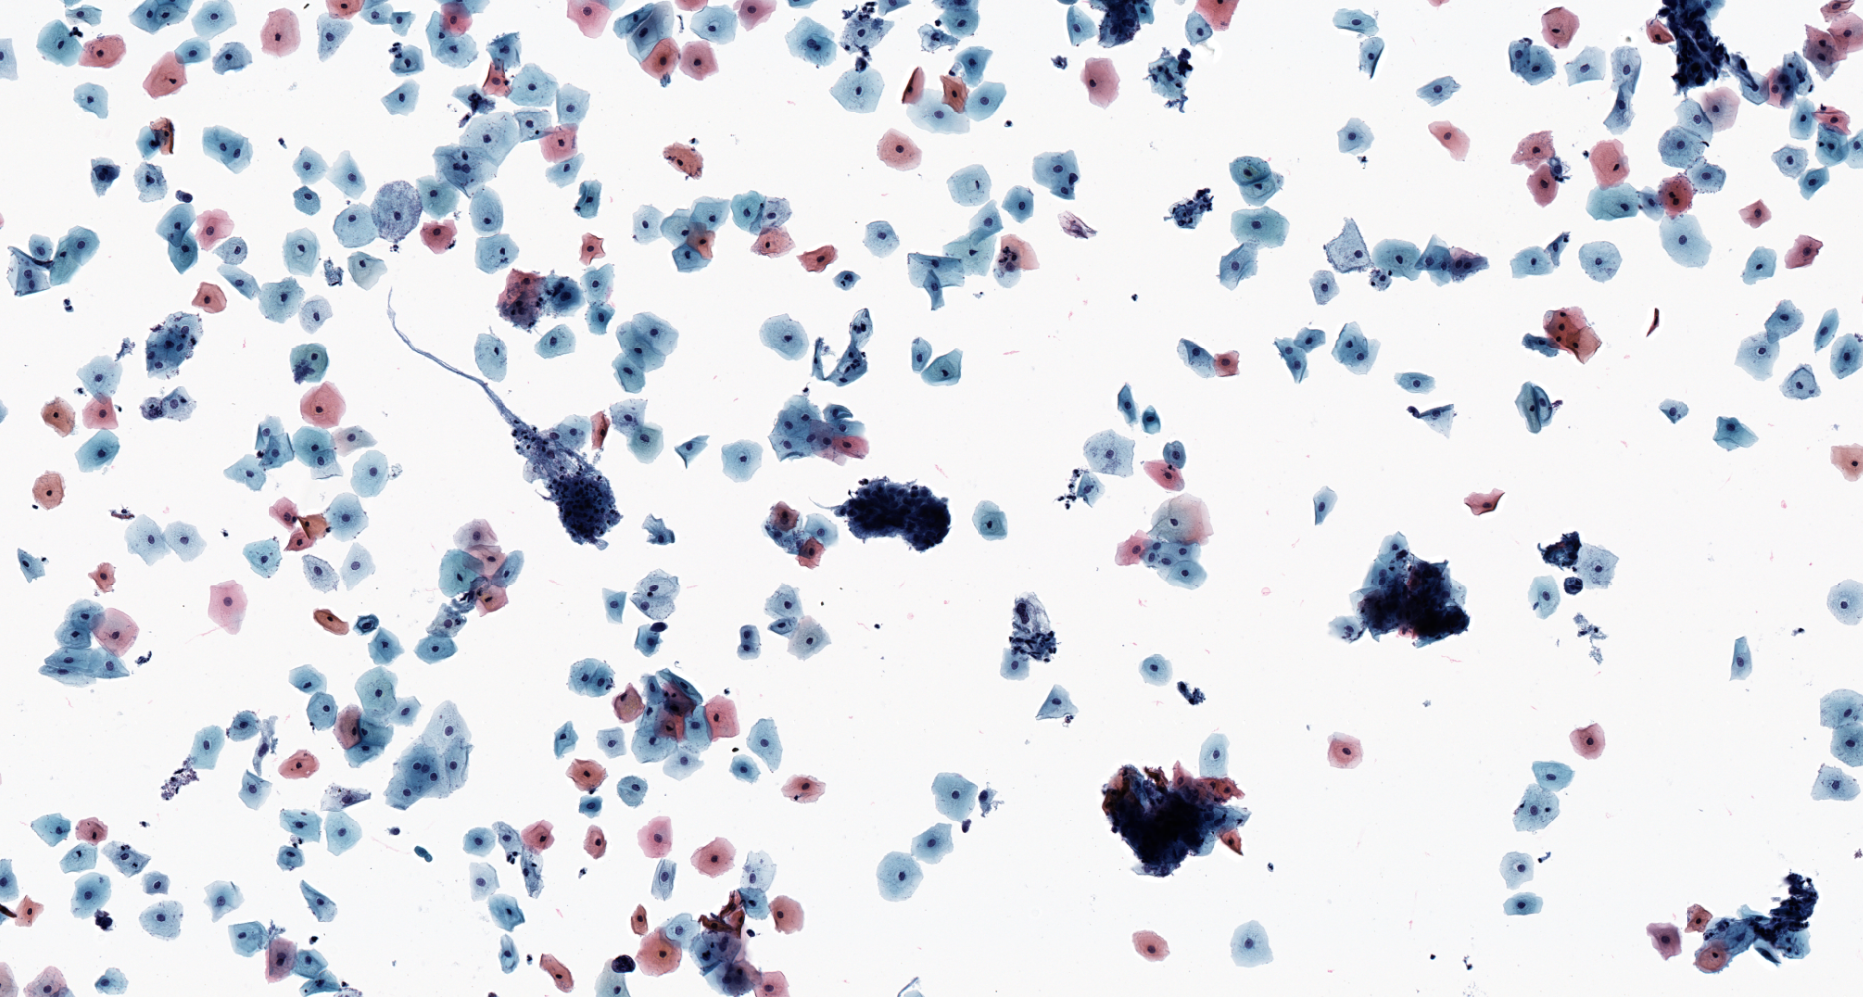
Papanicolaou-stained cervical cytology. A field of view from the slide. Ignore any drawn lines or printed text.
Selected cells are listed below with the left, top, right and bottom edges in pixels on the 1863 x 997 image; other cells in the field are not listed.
Endocervical glandular cell(s) at left=825, top=466, right=964, bottom=558
Endocervical glandular cell(s) at left=1659, top=0, right=1757, bottom=102